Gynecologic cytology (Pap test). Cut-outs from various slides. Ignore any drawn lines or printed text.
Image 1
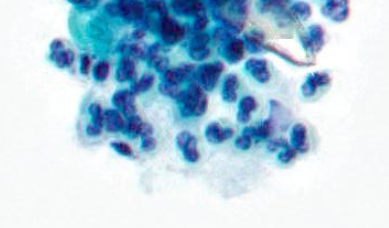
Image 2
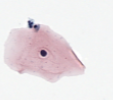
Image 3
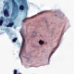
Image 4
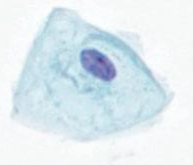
Image 1: neutrophil(s)
Image 2: superficial squamous cell(s)
Image 3: superficial squamous cell(s)
Image 4: intermediate squamous cell(s)